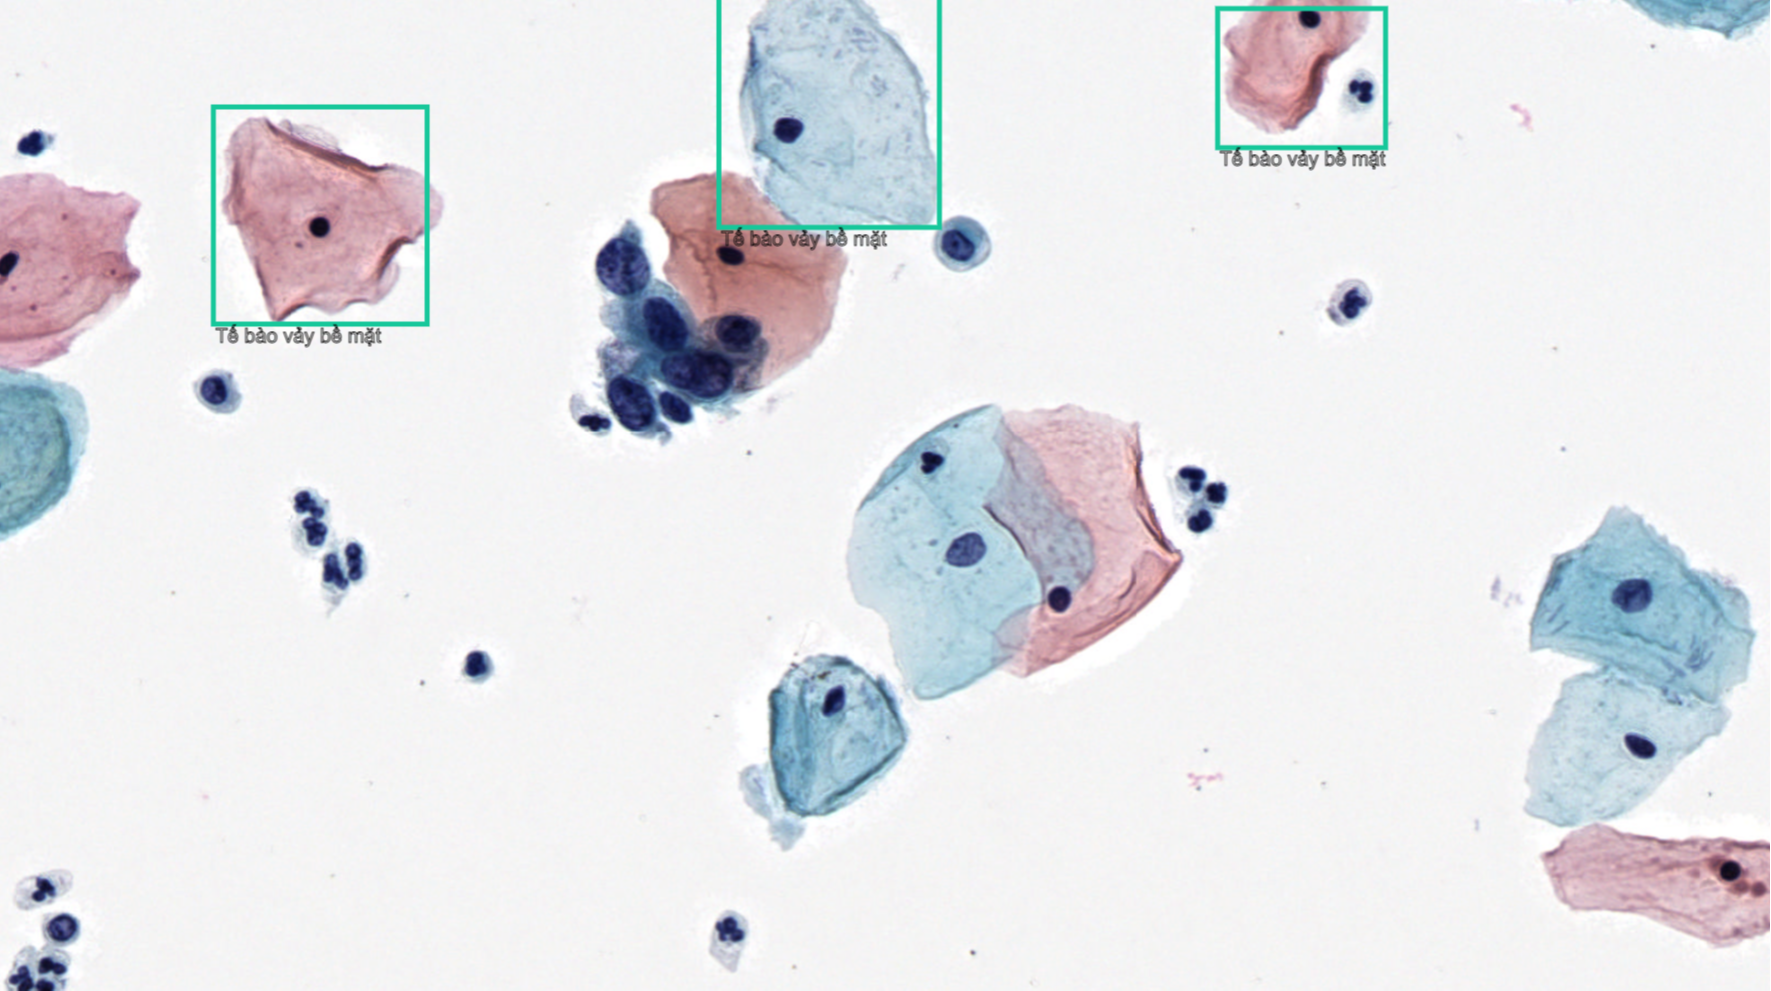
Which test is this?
Papanicolaou-stained cervical cytology.
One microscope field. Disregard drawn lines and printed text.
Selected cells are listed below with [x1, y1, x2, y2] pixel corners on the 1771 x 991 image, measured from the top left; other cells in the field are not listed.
Superficial squamous cell(s) at [214, 107, 428, 325]
Superficial squamous cell(s) at [719, 0, 940, 228]
Superficial squamous cell(s) at [740, 644, 903, 817]
Superficial squamous cell(s) at [969, 421, 1210, 676]
Superficial squamous cell(s) at [1218, 9, 1386, 148]
Superficial squamous cell(s) at [1537, 655, 1705, 842]